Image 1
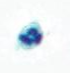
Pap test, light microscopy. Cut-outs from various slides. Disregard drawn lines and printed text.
Interpretation: neutrophil(s).
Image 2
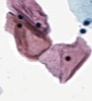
The finding here is superficial squamous cell(s).
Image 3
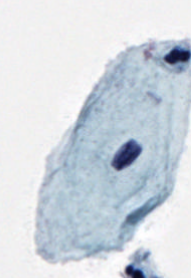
The finding here is intermediate squamous cell(s).